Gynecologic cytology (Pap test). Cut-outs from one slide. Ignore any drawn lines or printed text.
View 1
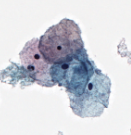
{"finding": "Gardnerella vaginalis", "category": "organism"}
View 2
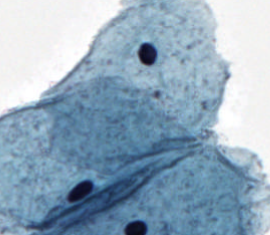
{"finding": "superficial squamous cell(s)", "category": "normal cellular component"}
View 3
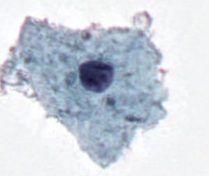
{"finding": "intermediate squamous cell(s)", "category": "normal cellular component"}
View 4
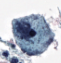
{"finding": "Gardnerella vaginalis", "category": "organism"}
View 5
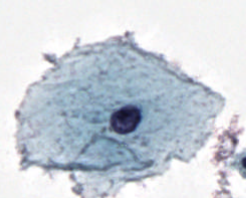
{"finding": "intermediate squamous cell(s)", "category": "normal cellular component"}
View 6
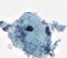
{"finding": "Gardnerella vaginalis", "category": "organism"}